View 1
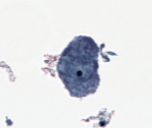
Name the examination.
Gynecologic cytology (Pap test).
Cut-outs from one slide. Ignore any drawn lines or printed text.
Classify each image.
Gardnerella vaginalis (shift in flora suggestive of bacterial vaginosis). Category: organism.
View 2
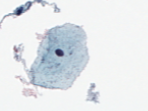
Interpretation: superficial squamous cell(s).
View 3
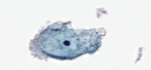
Seen here: superficial squamous cell(s) (category: normal cellular component).
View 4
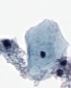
Interpretation: superficial squamous cell(s).
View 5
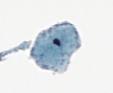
This shows superficial squamous cell(s).